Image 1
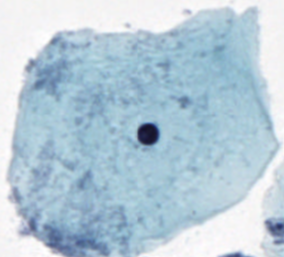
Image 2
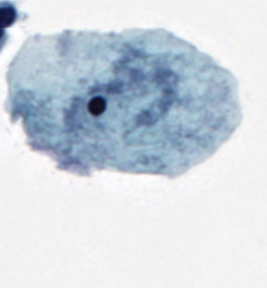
Gynecologic cytology (Pap test).
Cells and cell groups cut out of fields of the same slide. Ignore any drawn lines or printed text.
Image 1: superficial squamous cell(s)
Image 2: superficial squamous cell(s)